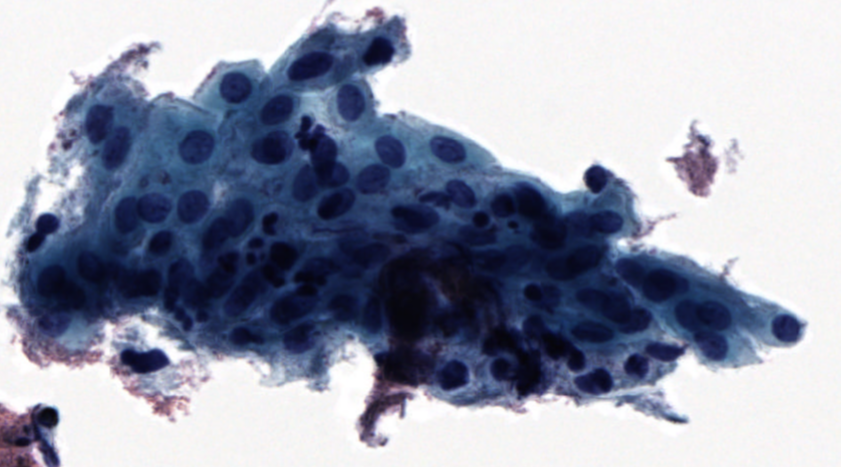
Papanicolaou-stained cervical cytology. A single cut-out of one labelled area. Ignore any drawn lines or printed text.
Finding: squamous metaplasia
Category: non-neoplastic finding